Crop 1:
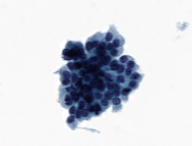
Gynecologic cytology (Pap test).
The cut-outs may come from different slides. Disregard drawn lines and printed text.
Seen here: endocervical cell(s) (category: normal cellular component).
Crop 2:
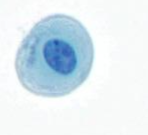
Seen here: parabasal cell(s) (category: normal cellular component).
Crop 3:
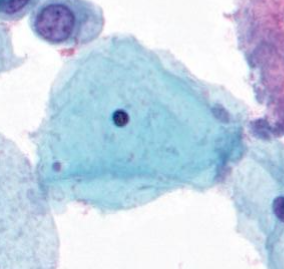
Interpretation: superficial squamous cell(s).
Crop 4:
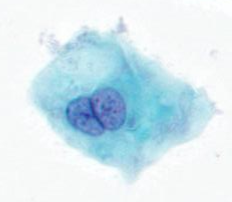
Read as ASC-US.
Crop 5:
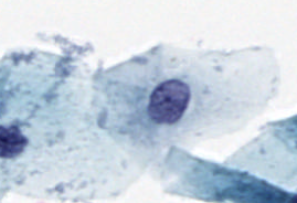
Seen here: intermediate squamous cell(s) (category: normal cellular component).